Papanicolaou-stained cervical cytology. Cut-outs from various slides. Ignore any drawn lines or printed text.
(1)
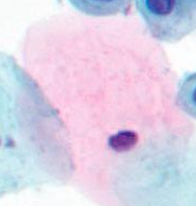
Superficial squamous cell(s). Category: normal cellular component.
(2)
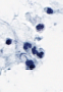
This shows polymorphonuclear neutrophil(s).
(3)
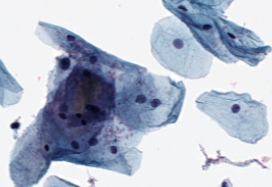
This shows intermediate squamous cell(s).
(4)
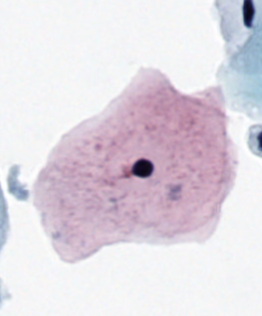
Read as superficial squamous cell(s).
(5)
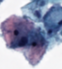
Read as shift in flora suggestive of bacterial vaginosis.
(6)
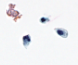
Read as polymorphonuclear neutrophil(s).
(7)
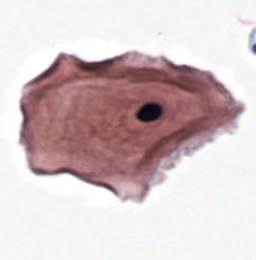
Superficial squamous cell(s). Category: normal cellular component.
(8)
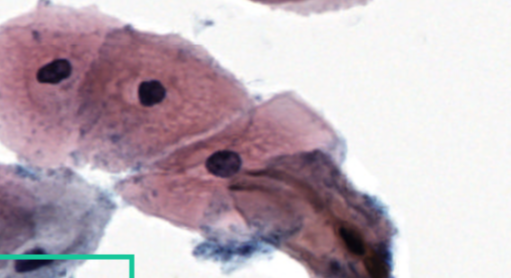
Superficial squamous cell(s). Category: normal cellular component.